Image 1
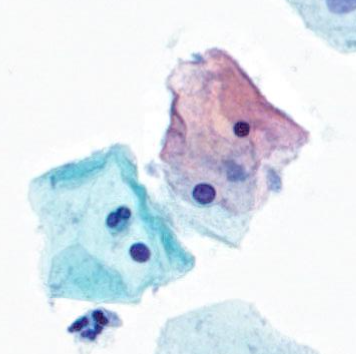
Pap test, light microscopy.
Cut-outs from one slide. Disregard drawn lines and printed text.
The finding here is superficial squamous cell(s).
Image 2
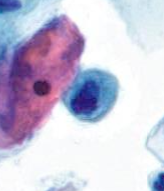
Interpretation: atypical squamous cells, cannot exclude HSIL (ASC-H).
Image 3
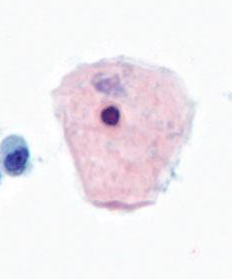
Interpretation: superficial squamous cell(s).
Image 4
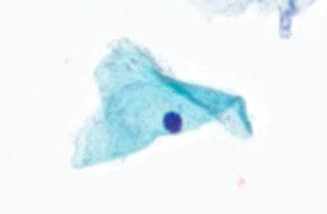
Superficial squamous cell(s).
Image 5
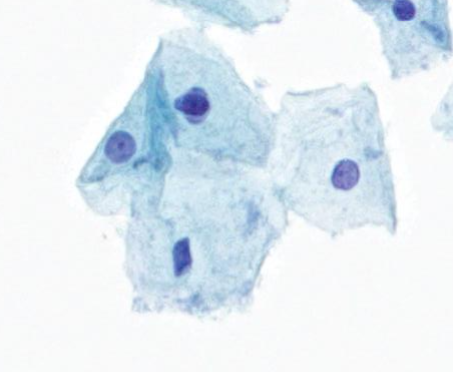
This shows intermediate squamous cell(s).
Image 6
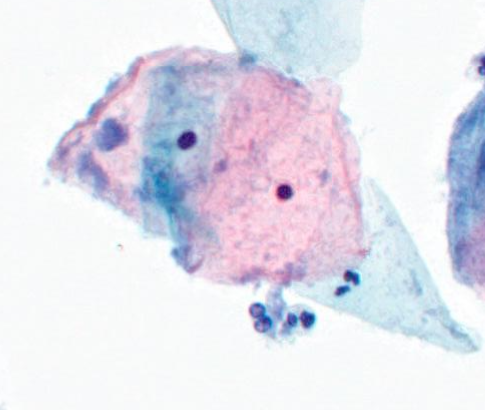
The finding here is superficial squamous cell(s).
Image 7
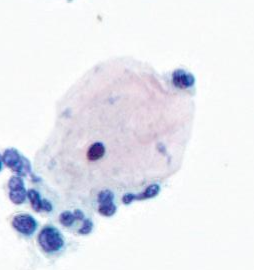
Read as superficial squamous cell(s).
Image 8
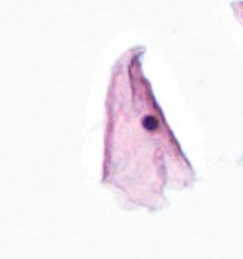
This shows superficial squamous cell(s).